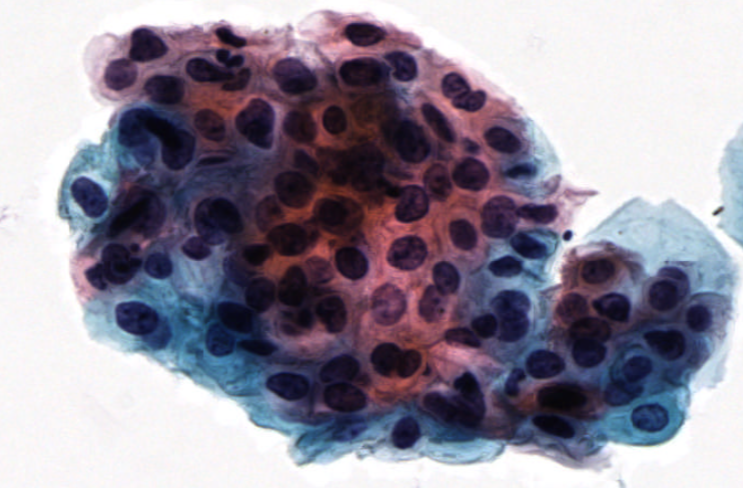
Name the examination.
Cervical cytology, Papanicolaou stain.
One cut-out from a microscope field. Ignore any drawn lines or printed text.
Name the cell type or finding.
Seen here: high-grade squamous intraepithelial lesion (HSIL) (category: epithelial cell abnormality, squamous).